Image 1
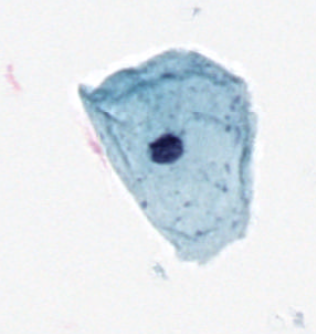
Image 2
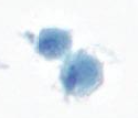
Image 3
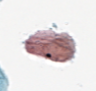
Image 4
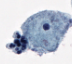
Cervical Pap test under the microscope.
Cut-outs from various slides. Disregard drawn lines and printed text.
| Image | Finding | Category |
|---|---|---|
| 1 | intermediate squamous cell(s) | normal cellular component |
| 2 | Trichomonas vaginalis | organism |
| 3 | superficial squamous cell(s) | normal cellular component |
| 4 | intermediate squamous cell(s) | normal cellular component |